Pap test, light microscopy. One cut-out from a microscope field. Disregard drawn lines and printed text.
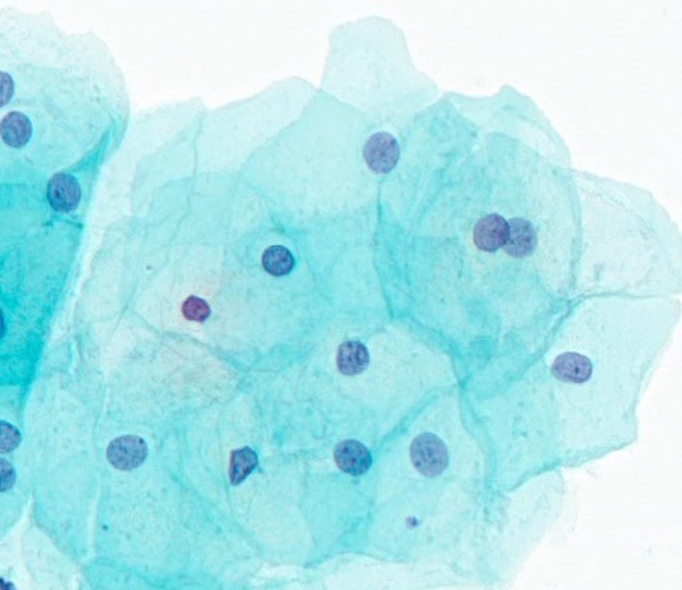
Finding: intermediate squamous cell(s)
Category: normal cellular component